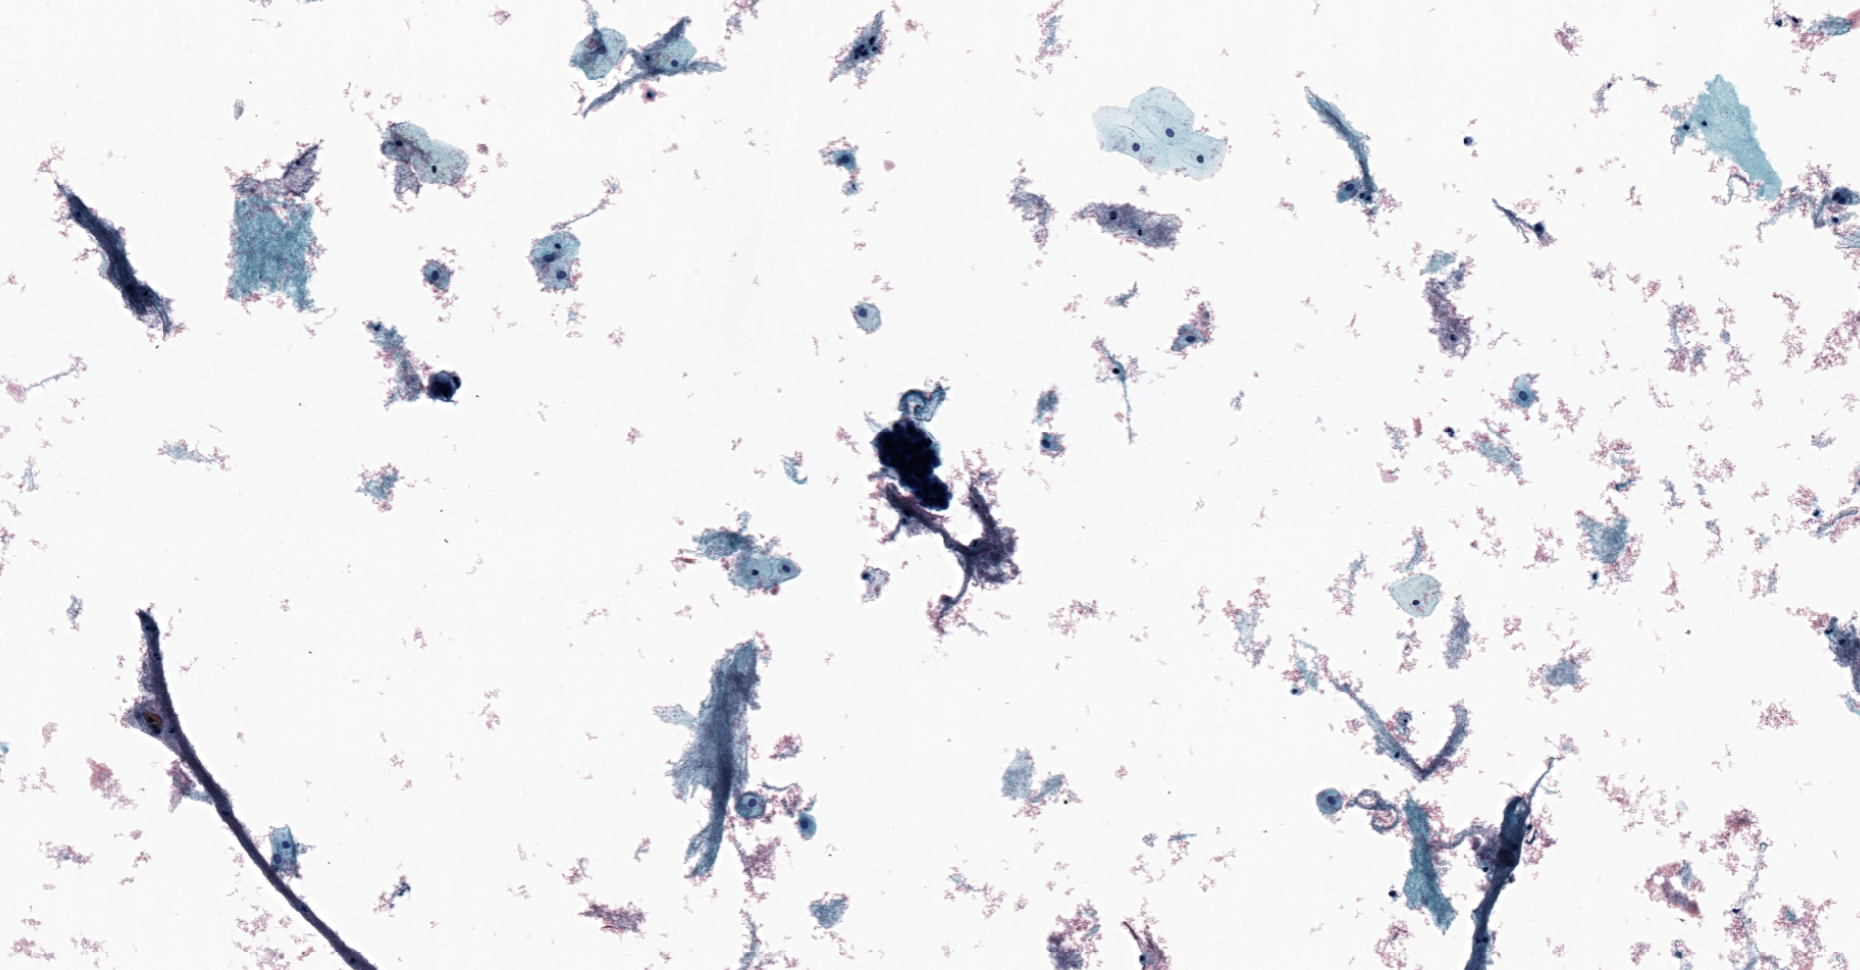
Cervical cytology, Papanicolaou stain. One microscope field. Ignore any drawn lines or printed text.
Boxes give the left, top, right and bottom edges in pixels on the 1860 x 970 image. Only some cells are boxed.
Squamous metaplasia at left=775, top=797, right=834, bottom=854
Squamous metaplasia at left=1168, top=308, right=1225, bottom=378
Squamous metaplasia at left=1309, top=774, right=1356, bottom=820
Squamous metaplasia at left=1316, top=166, right=1380, bottom=225
Squamous metaplasia at left=1497, top=363, right=1560, bottom=440